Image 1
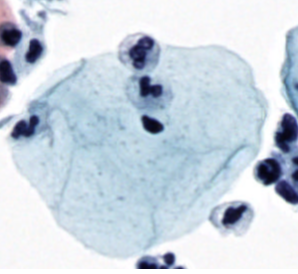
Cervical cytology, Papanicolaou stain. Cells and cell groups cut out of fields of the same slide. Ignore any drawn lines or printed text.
This shows superficial squamous cell(s).
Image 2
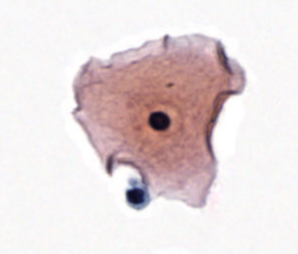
Superficial squamous cell(s). Category: normal cellular component.
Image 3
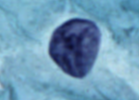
This shows ASC-US.